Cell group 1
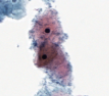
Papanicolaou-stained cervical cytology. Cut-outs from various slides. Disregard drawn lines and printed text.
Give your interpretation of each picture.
Gardnerella vaginalis. Category: organism.
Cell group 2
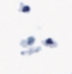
Read as Trichomonas vaginalis.
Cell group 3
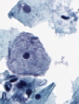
Gardnerella vaginalis.
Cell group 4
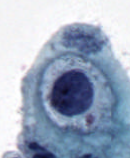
Low-grade squamous intraepithelial lesion (LSIL). Category: epithelial cell abnormality, squamous.
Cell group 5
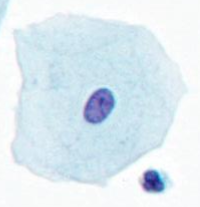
Interpretation: intermediate squamous cell(s).
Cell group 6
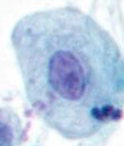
This shows squamous metaplasia.
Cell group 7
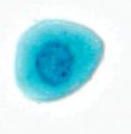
Read as parabasal cell(s).
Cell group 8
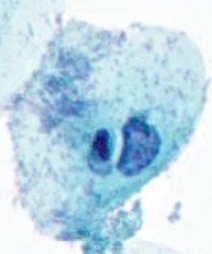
The finding here is Gardnerella vaginalis.